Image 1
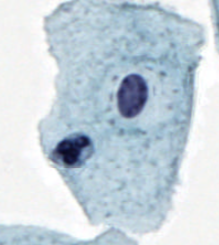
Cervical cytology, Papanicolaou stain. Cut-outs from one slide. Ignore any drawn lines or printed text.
Finding: intermediate squamous cell(s)
Category: normal cellular component
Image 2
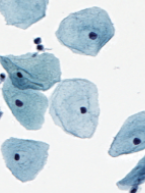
Finding: intermediate squamous cell(s)
Category: normal cellular component
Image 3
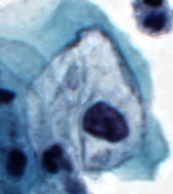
Finding: low-grade squamous intraepithelial lesion (LSIL)
Category: epithelial cell abnormality, squamous
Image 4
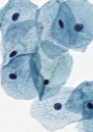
Finding: intermediate squamous cell(s)
Category: normal cellular component
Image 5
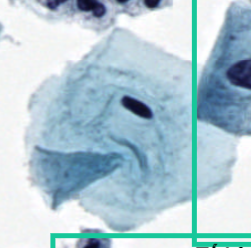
Finding: intermediate squamous cell(s)
Category: normal cellular component